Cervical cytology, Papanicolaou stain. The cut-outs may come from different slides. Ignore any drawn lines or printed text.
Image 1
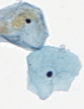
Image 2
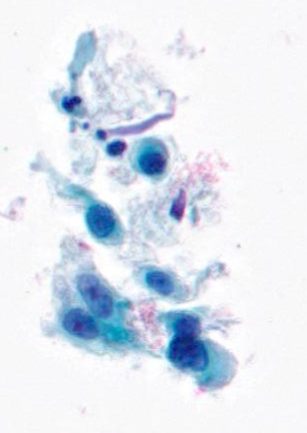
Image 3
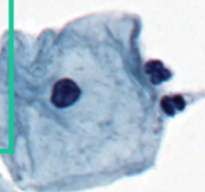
Image 1: superficial squamous cell(s)
Image 2: HSIL
Image 3: intermediate squamous cell(s)